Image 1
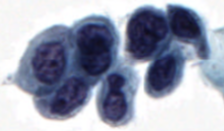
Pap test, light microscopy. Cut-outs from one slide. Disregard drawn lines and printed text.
{"finding": "HSIL", "category": "epithelial cell abnormality, squamous"}
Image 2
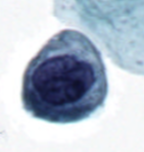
{"finding": "ASC-H", "category": "epithelial cell abnormality, squamous"}